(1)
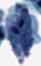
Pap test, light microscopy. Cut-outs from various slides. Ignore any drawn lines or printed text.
This shows Gardnerella vaginalis (shift in flora suggestive of bacterial vaginosis).
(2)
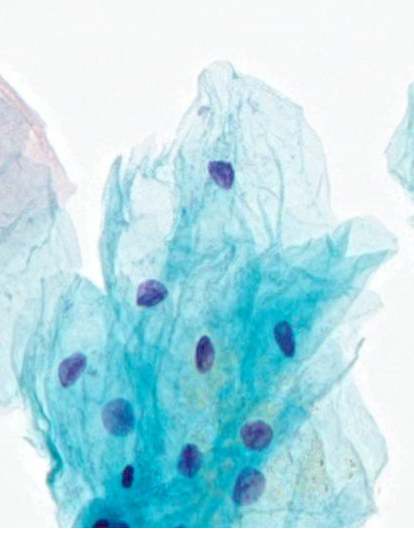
Intermediate squamous cell(s). Category: normal cellular component.
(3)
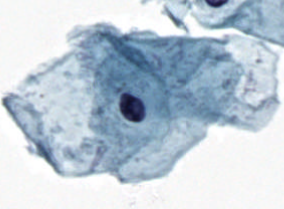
This shows superficial squamous cell(s).
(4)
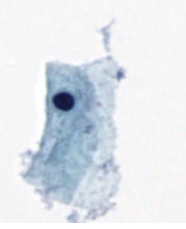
This shows intermediate squamous cell(s).
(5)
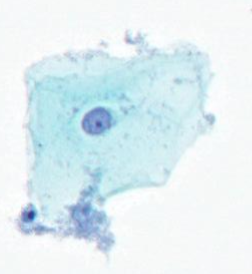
Intermediate squamous cell(s).